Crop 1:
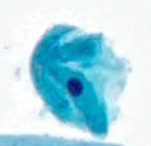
Papanicolaou-stained cervical cytology.
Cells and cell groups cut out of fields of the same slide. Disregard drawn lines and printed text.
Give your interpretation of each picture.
Superficial squamous cell(s). Category: normal cellular component.
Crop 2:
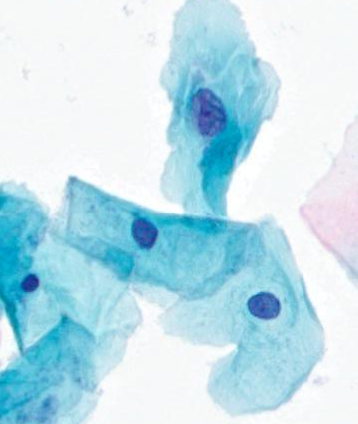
Interpretation: intermediate squamous cell(s).
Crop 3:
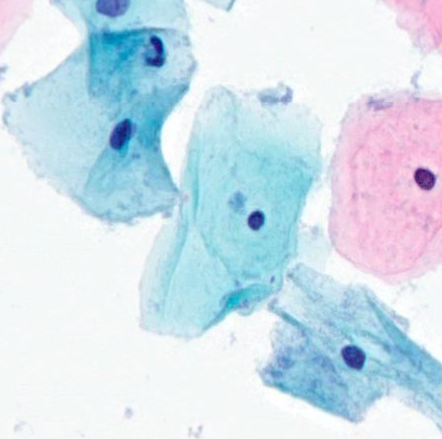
Seen here: superficial squamous cell(s) (category: normal cellular component).
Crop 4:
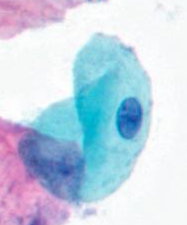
Seen here: intermediate squamous cell(s) (category: normal cellular component).
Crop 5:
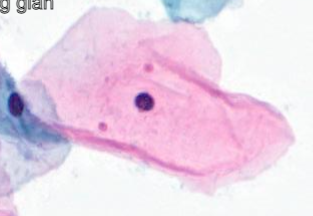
Superficial squamous cell(s). Category: normal cellular component.